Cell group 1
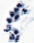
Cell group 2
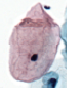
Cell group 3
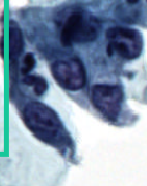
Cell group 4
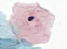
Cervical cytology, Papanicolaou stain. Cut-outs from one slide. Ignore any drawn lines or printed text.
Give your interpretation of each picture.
Cell group 1: neutrophil(s)
Cell group 2: superficial squamous cell(s)
Cell group 3: high-grade squamous intraepithelial lesion (HSIL)
Cell group 4: superficial squamous cell(s)